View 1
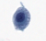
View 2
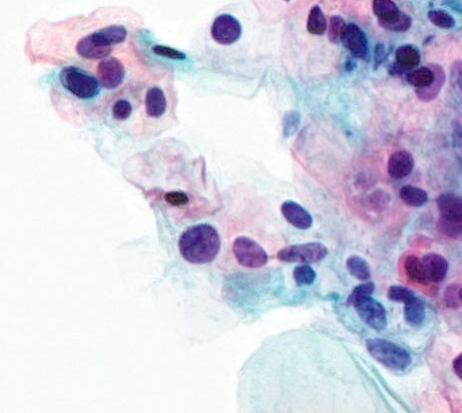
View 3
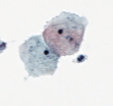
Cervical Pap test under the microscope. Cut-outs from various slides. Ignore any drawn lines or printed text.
View 1: parabasal cell(s)
View 2: HSIL
View 3: superficial squamous cell(s)